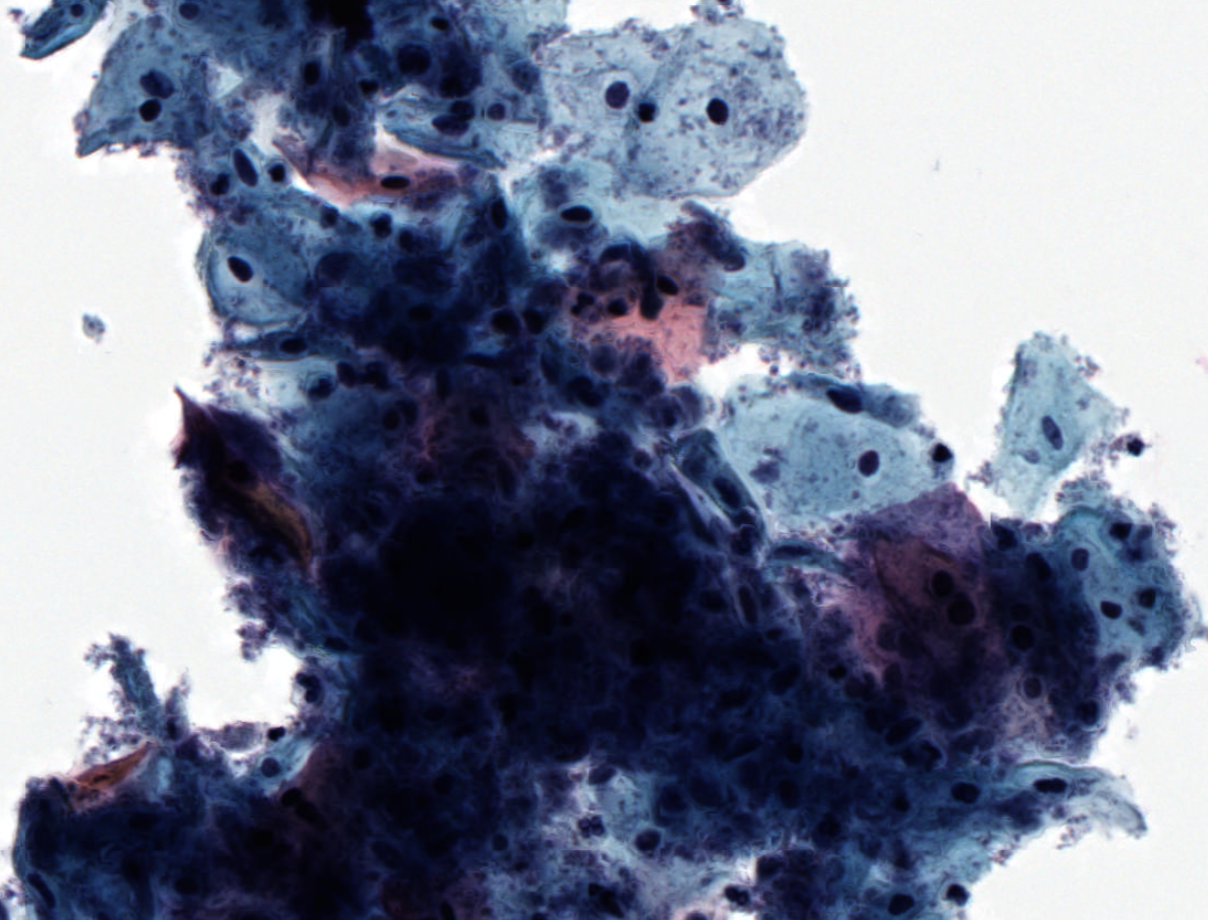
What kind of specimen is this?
Gynecologic cytology (Pap test).
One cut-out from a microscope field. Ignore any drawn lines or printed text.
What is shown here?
Trichomonas vaginalis. Category: organism.